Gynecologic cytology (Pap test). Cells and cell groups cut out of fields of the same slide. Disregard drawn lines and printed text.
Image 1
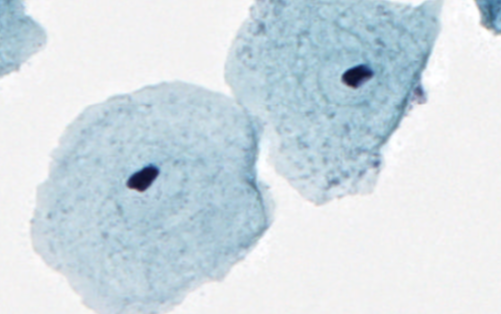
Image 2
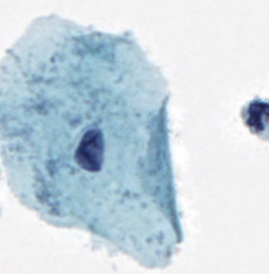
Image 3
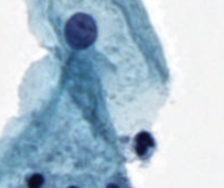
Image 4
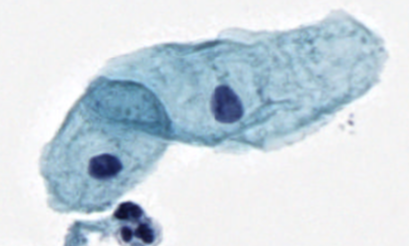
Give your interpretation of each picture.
Image 1: superficial squamous cell(s)
Image 2: intermediate squamous cell(s)
Image 3: intermediate squamous cell(s)
Image 4: intermediate squamous cell(s)